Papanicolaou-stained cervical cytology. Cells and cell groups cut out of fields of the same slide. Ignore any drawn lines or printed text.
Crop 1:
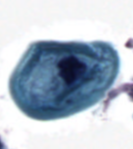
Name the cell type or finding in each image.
Squamous metaplasia.
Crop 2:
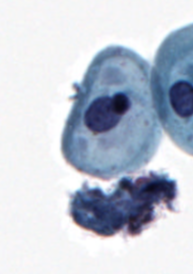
Read as squamous metaplasia.
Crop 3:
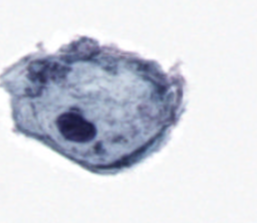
This shows ASC-US.
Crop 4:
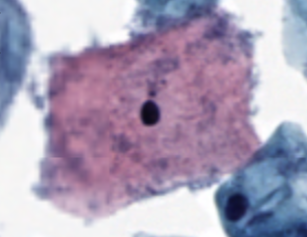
This shows superficial squamous cell(s).
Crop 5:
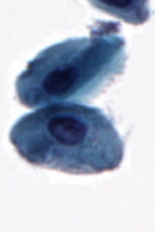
Interpretation: squamous metaplasia.
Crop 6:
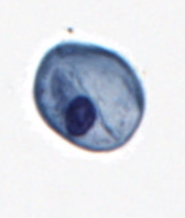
The finding here is ASC-US.